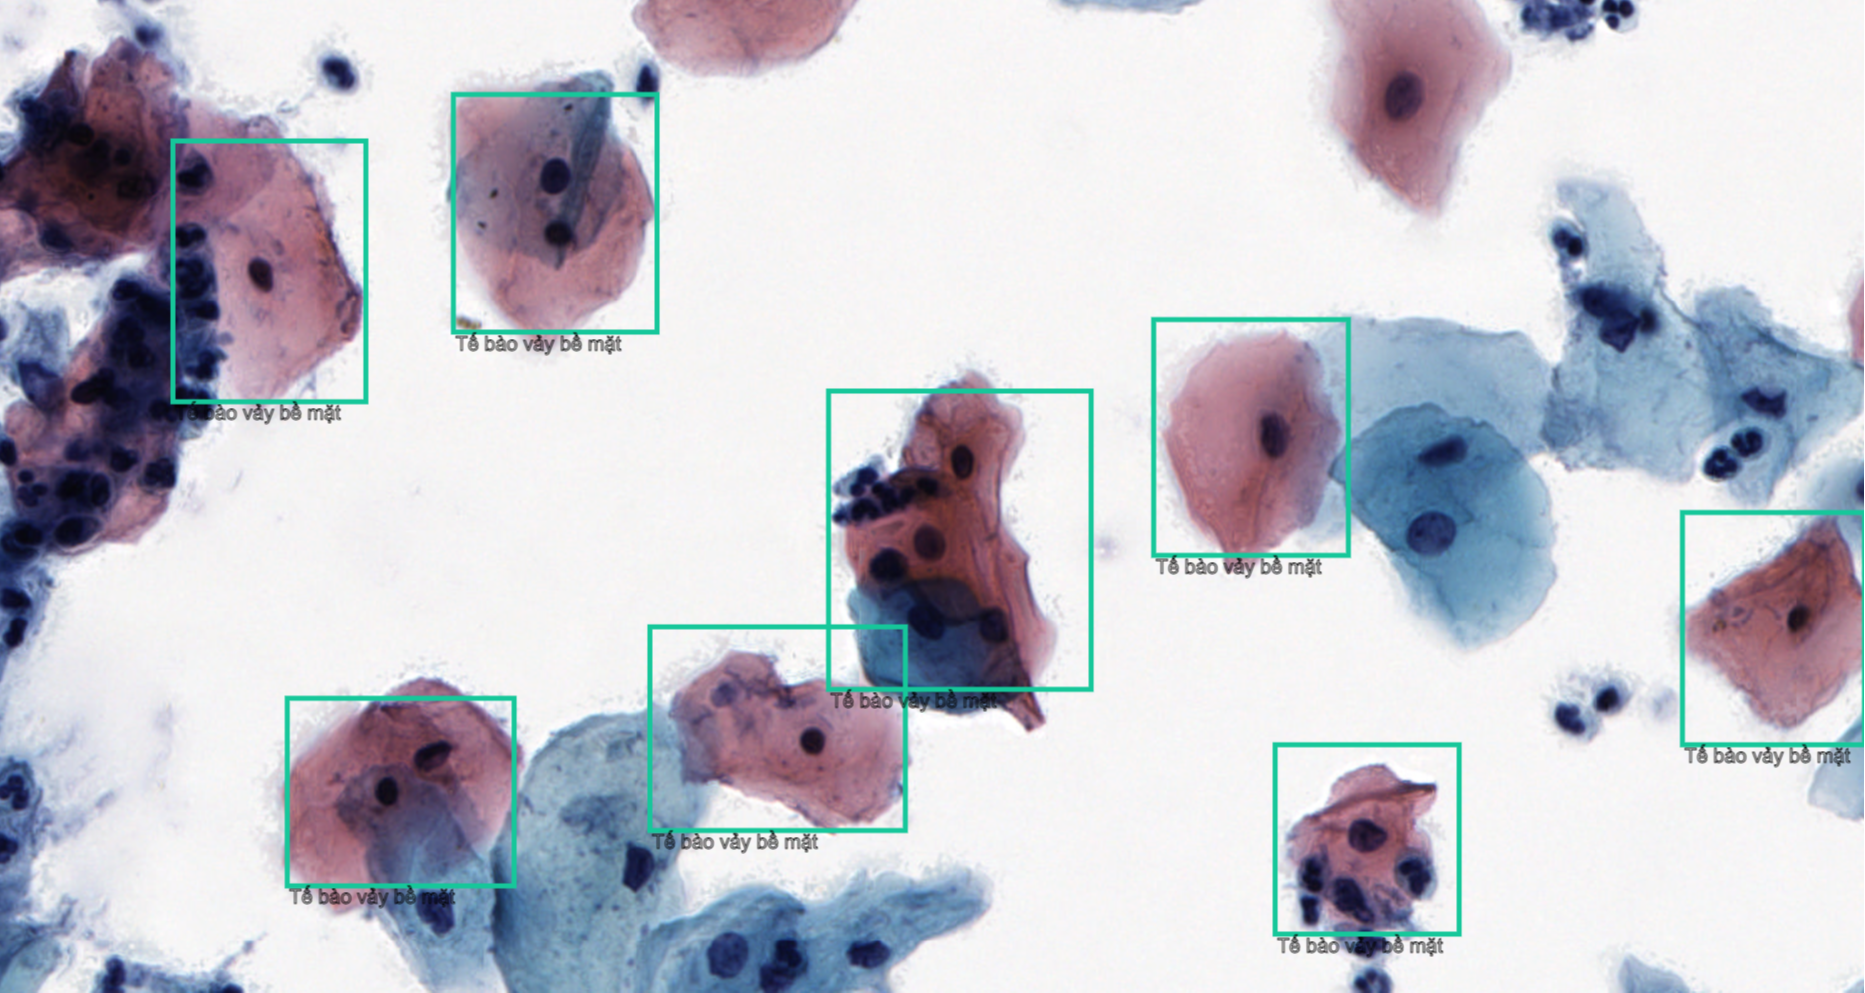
Cervical Pap test under the microscope.
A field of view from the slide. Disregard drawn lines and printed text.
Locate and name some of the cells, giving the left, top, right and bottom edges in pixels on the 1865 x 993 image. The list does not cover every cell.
Superficial squamous cell(s) at left=173, top=141, right=366, bottom=402
Superficial squamous cell(s) at left=288, top=699, right=515, bottom=886
Superficial squamous cell(s) at left=454, top=95, right=658, bottom=333
Superficial squamous cell(s) at left=650, top=627, right=906, bottom=831
Superficial squamous cell(s) at left=829, top=392, right=1092, bottom=690
Superficial squamous cell(s) at left=1154, top=320, right=1349, bottom=556
Superficial squamous cell(s) at left=1276, top=745, right=1460, bottom=935
Superficial squamous cell(s) at left=1683, top=513, right=1865, bottom=745